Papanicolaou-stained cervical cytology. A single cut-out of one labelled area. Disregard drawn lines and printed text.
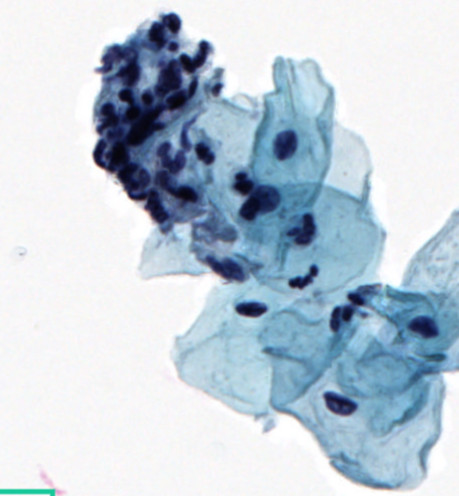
Finding: intermediate squamous cell(s)
Category: normal cellular component